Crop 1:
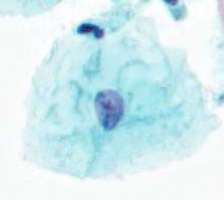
Cervical Pap test under the microscope.
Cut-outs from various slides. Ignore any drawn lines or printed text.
Intermediate squamous cell(s). Category: normal cellular component.
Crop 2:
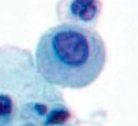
Interpretation: parabasal cell(s).
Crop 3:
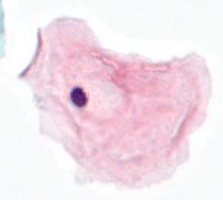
Read as superficial squamous cell(s).
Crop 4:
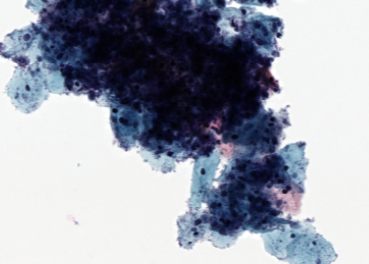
Seen here: Gardnerella vaginalis (category: organism).
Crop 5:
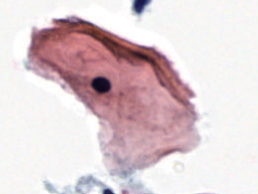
Seen here: superficial squamous cell(s) (category: normal cellular component).
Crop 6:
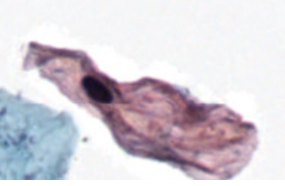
Seen here: superficial squamous cell(s) (category: normal cellular component).